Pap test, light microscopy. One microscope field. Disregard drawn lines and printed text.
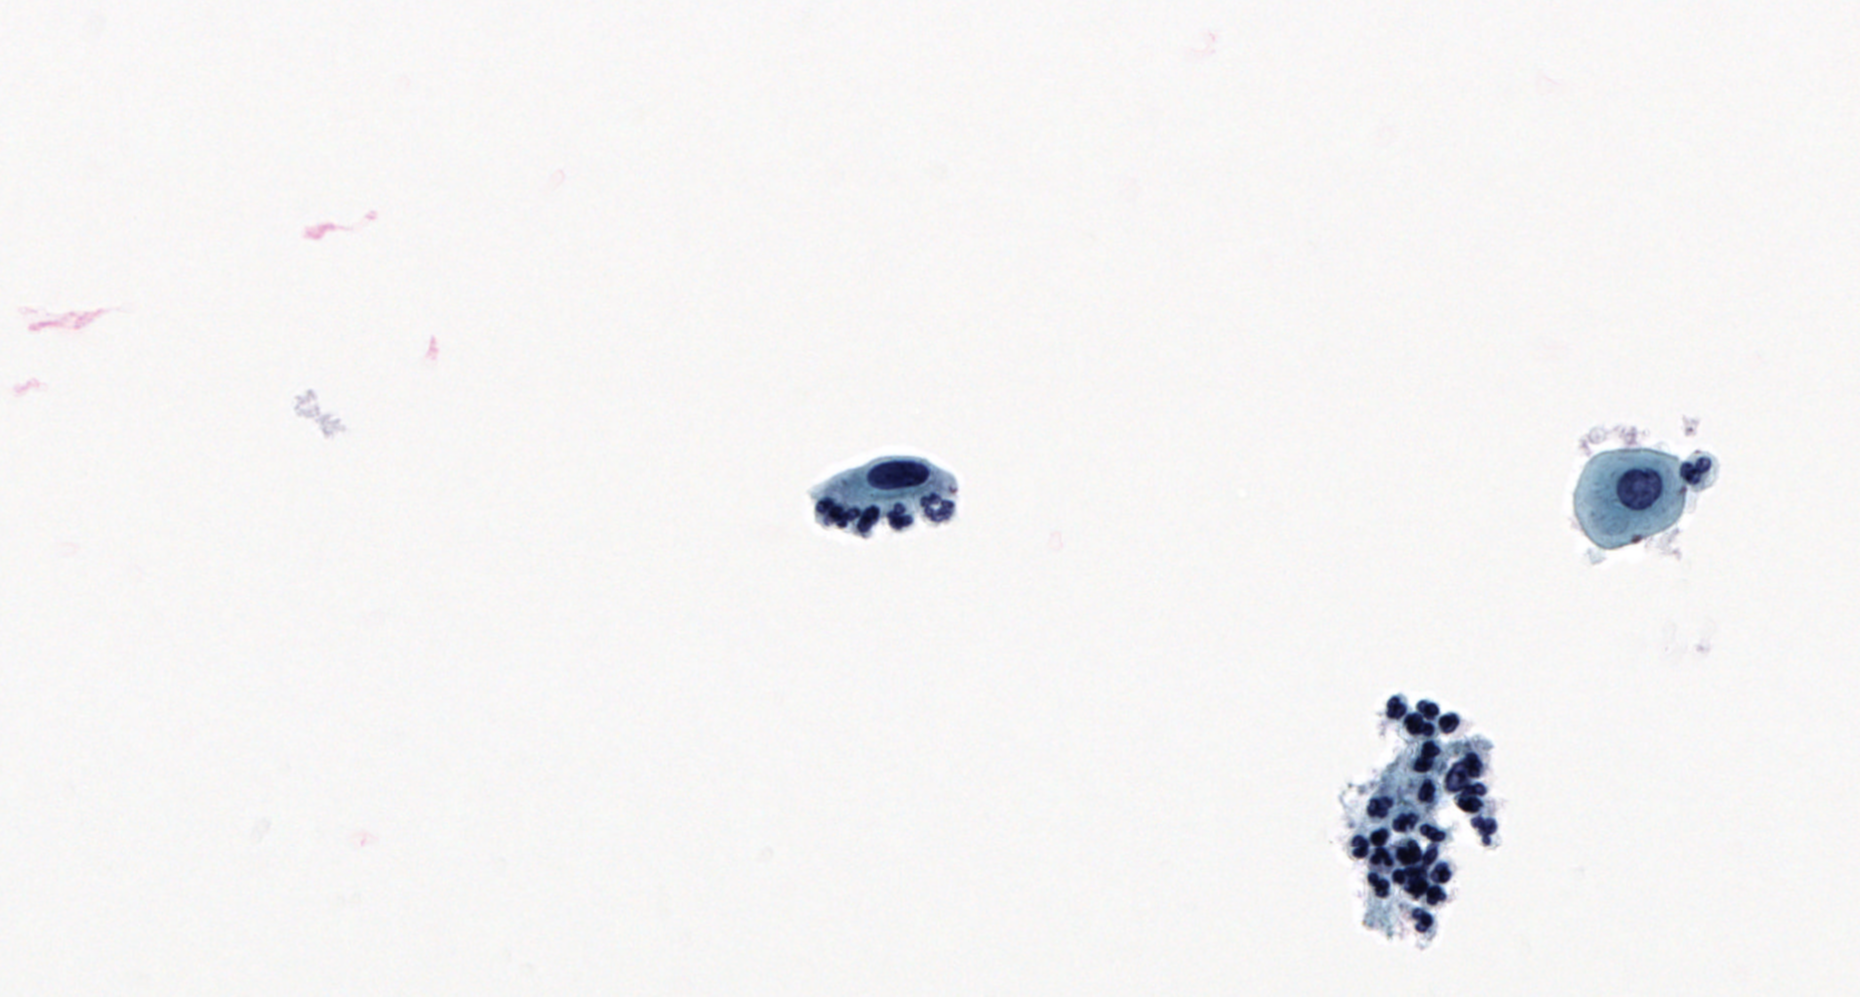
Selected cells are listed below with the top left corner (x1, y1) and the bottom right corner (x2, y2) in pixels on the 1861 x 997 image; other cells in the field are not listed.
LSIL at x1=730, y1=357, x2=1090, y2=615
Polymorphonuclear neutrophil(s) at x1=1262, y1=644, x2=1708, y2=997
LSIL at x1=1415, y1=362, x2=1834, y2=628